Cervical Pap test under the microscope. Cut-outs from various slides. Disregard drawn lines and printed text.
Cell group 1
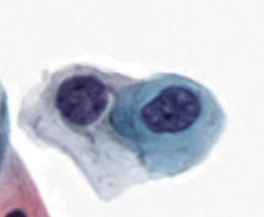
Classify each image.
This shows low-grade squamous intraepithelial lesion (LSIL).
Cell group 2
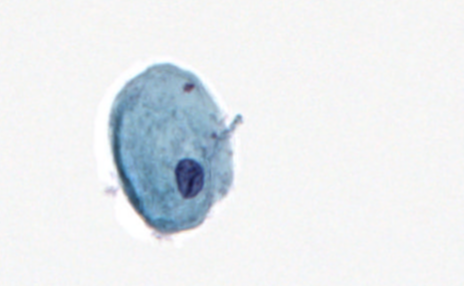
Interpretation: intermediate squamous cell(s).